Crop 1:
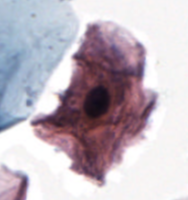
Pap test, light microscopy.
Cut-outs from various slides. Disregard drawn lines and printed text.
Seen here: superficial squamous cell(s) (category: normal cellular component).
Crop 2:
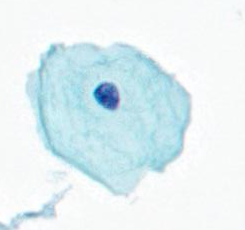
Intermediate squamous cell(s). Category: normal cellular component.
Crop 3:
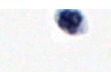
Polymorphonuclear neutrophil(s).
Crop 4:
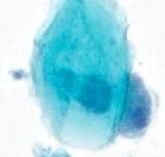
Read as intermediate squamous cell(s).
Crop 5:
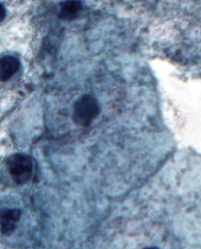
Superficial squamous cell(s). Category: normal cellular component.
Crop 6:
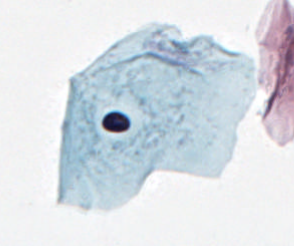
Read as intermediate squamous cell(s).